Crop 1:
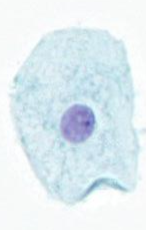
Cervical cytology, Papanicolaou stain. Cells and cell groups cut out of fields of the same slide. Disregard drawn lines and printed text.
Seen here: intermediate squamous cell(s) (category: normal cellular component).
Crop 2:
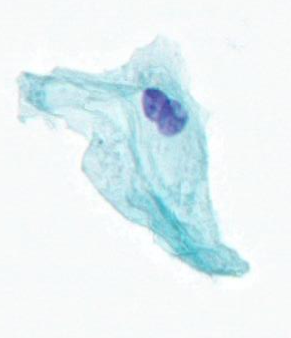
The finding here is intermediate squamous cell(s).
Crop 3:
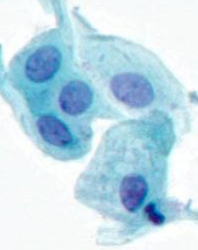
Squamous metaplasia. Category: non-neoplastic finding.
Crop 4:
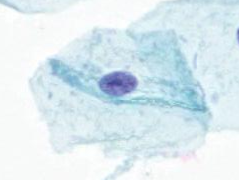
Intermediate squamous cell(s).
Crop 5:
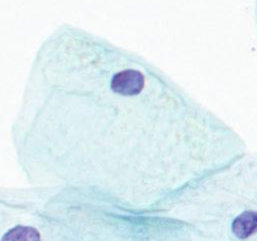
Intermediate squamous cell(s). Category: normal cellular component.
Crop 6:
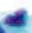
The finding here is polymorphonuclear neutrophil(s).
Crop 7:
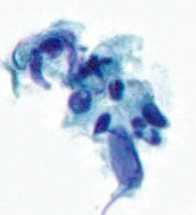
Atypical glandular cells, favor neoplastic.
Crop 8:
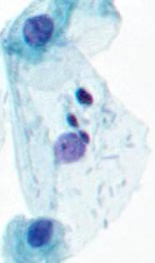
Interpretation: intermediate squamous cell(s).